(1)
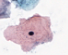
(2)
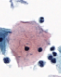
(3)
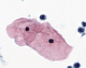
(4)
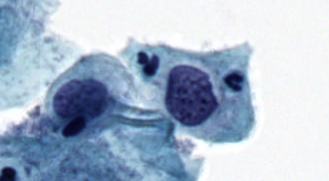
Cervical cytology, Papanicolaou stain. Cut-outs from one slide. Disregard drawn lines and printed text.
Image 1: superficial squamous cell(s)
Image 2: superficial squamous cell(s)
Image 3: superficial squamous cell(s)
Image 4: high-grade squamous intraepithelial lesion (HSIL)